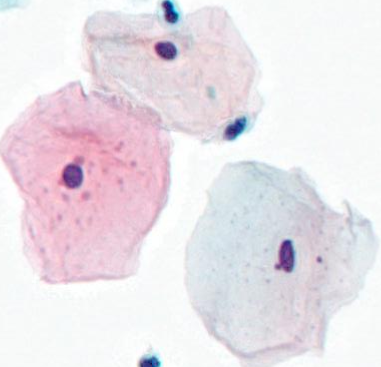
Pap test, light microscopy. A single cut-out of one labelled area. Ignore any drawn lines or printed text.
This shows superficial squamous cell(s).